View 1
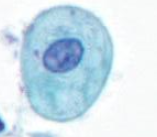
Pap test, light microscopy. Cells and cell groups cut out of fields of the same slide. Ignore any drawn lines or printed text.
Finding: squamous metaplasia
Category: non-neoplastic finding
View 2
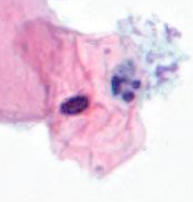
Finding: superficial squamous cell(s)
Category: normal cellular component
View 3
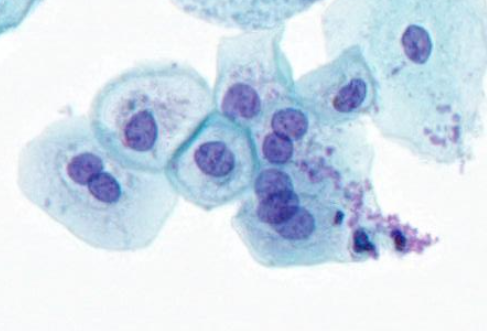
Finding: low-grade squamous intraepithelial lesion (LSIL)
Category: epithelial cell abnormality, squamous
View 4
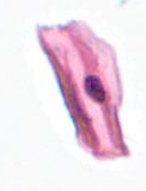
Finding: superficial squamous cell(s)
Category: normal cellular component
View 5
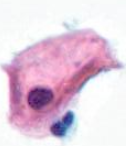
Finding: superficial squamous cell(s)
Category: normal cellular component